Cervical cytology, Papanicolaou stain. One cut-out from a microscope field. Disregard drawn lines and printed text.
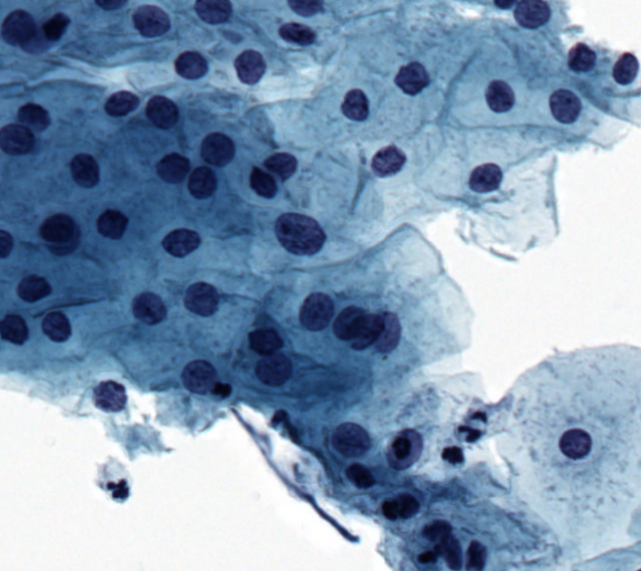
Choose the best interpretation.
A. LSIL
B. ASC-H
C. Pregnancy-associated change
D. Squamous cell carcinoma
A. LSIL